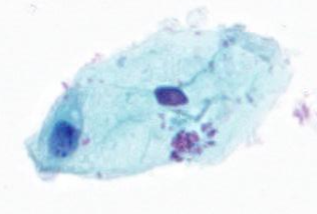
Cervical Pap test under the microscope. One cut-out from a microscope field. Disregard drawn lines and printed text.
Finding: intermediate squamous cell(s)
Category: normal cellular component